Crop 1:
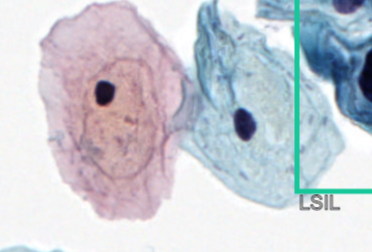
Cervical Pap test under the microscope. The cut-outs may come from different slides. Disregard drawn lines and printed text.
Superficial squamous cell(s).
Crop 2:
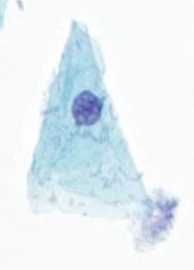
Read as intermediate squamous cell(s).
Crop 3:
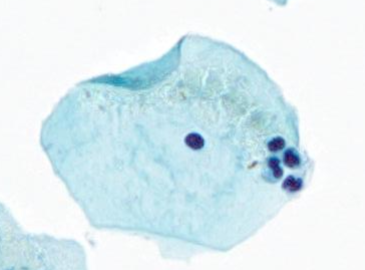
Superficial squamous cell(s). Category: normal cellular component.
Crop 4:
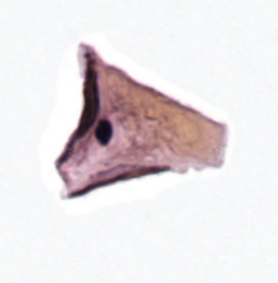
Superficial squamous cell(s). Category: normal cellular component.